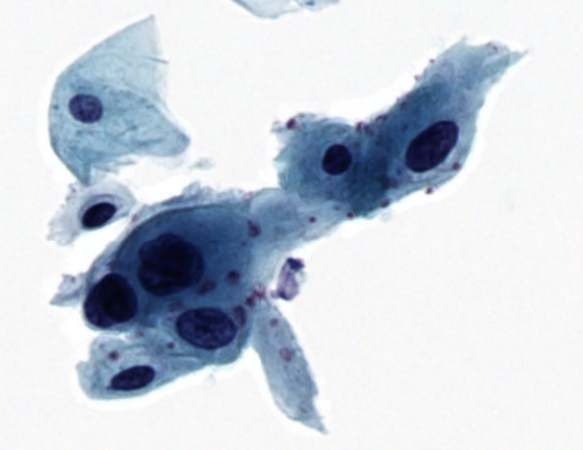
Gynecologic cytology (Pap test).
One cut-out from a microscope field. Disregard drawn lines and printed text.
The finding here is atypical squamous cells, cannot exclude HSIL (ASC-H).